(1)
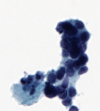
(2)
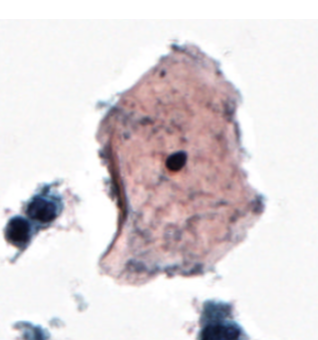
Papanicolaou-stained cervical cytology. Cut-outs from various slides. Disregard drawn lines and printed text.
Image 1: HSIL
Image 2: superficial squamous cell(s)